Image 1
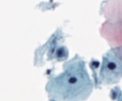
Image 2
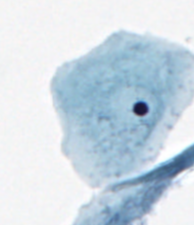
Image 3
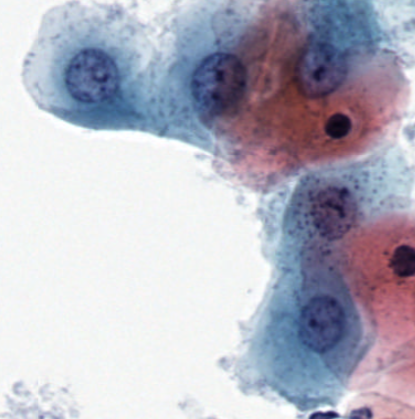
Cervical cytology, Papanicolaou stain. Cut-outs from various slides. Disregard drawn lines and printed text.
Image 1: Trichomonas vaginalis
Image 2: superficial squamous cell(s)
Image 3: squamous metaplasia